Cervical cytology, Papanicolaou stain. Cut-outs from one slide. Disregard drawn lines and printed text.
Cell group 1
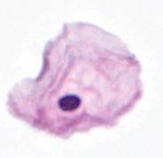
Read as superficial squamous cell(s).
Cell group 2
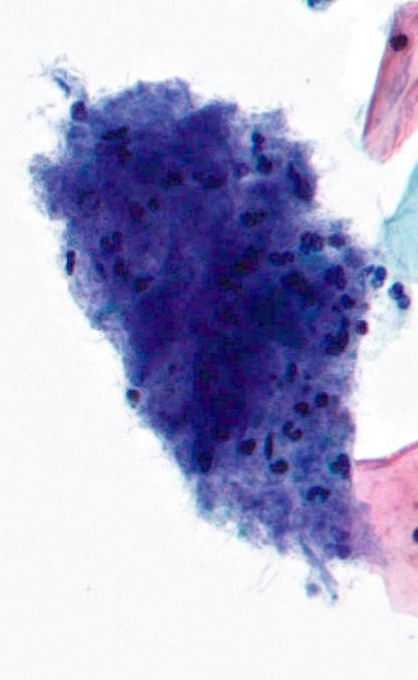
Seen here: bacteria morphologically consistent with Actinomyces spp. (category: organism).
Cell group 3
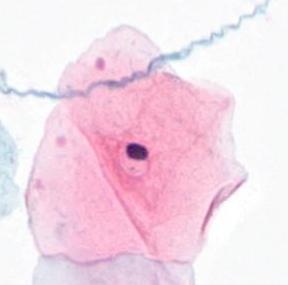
Seen here: superficial squamous cell(s) (category: normal cellular component).
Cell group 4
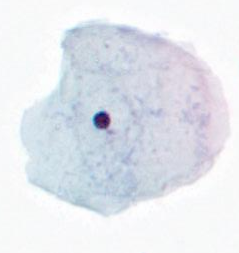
Interpretation: superficial squamous cell(s).
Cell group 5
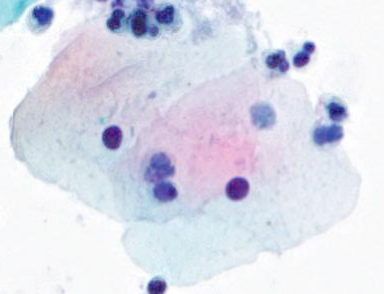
Read as superficial squamous cell(s).
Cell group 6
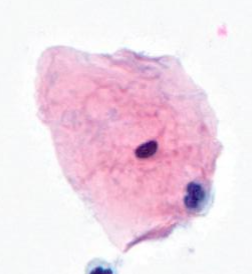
Superficial squamous cell(s). Category: normal cellular component.
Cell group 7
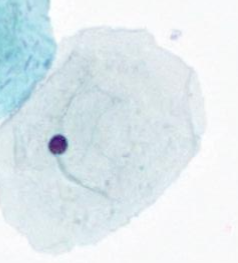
Superficial squamous cell(s).
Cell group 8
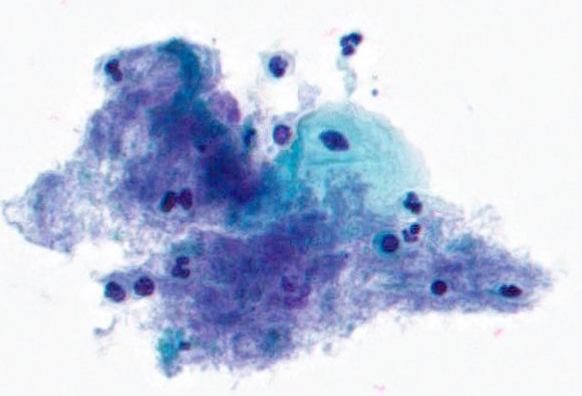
Interpretation: bacteria morphologically consistent with Actinomyces spp.